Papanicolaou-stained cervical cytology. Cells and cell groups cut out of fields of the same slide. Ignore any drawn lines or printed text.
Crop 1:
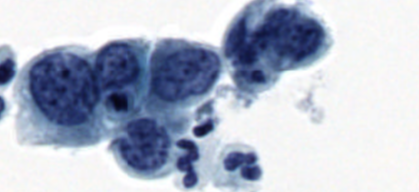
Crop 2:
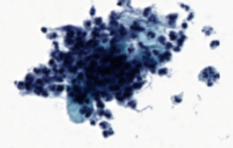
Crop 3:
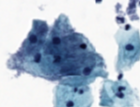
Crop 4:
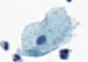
Crop 1: HSIL
Crop 2: polymorphonuclear neutrophil(s)
Crop 3: Gardnerella vaginalis
Crop 4: intermediate squamous cell(s)